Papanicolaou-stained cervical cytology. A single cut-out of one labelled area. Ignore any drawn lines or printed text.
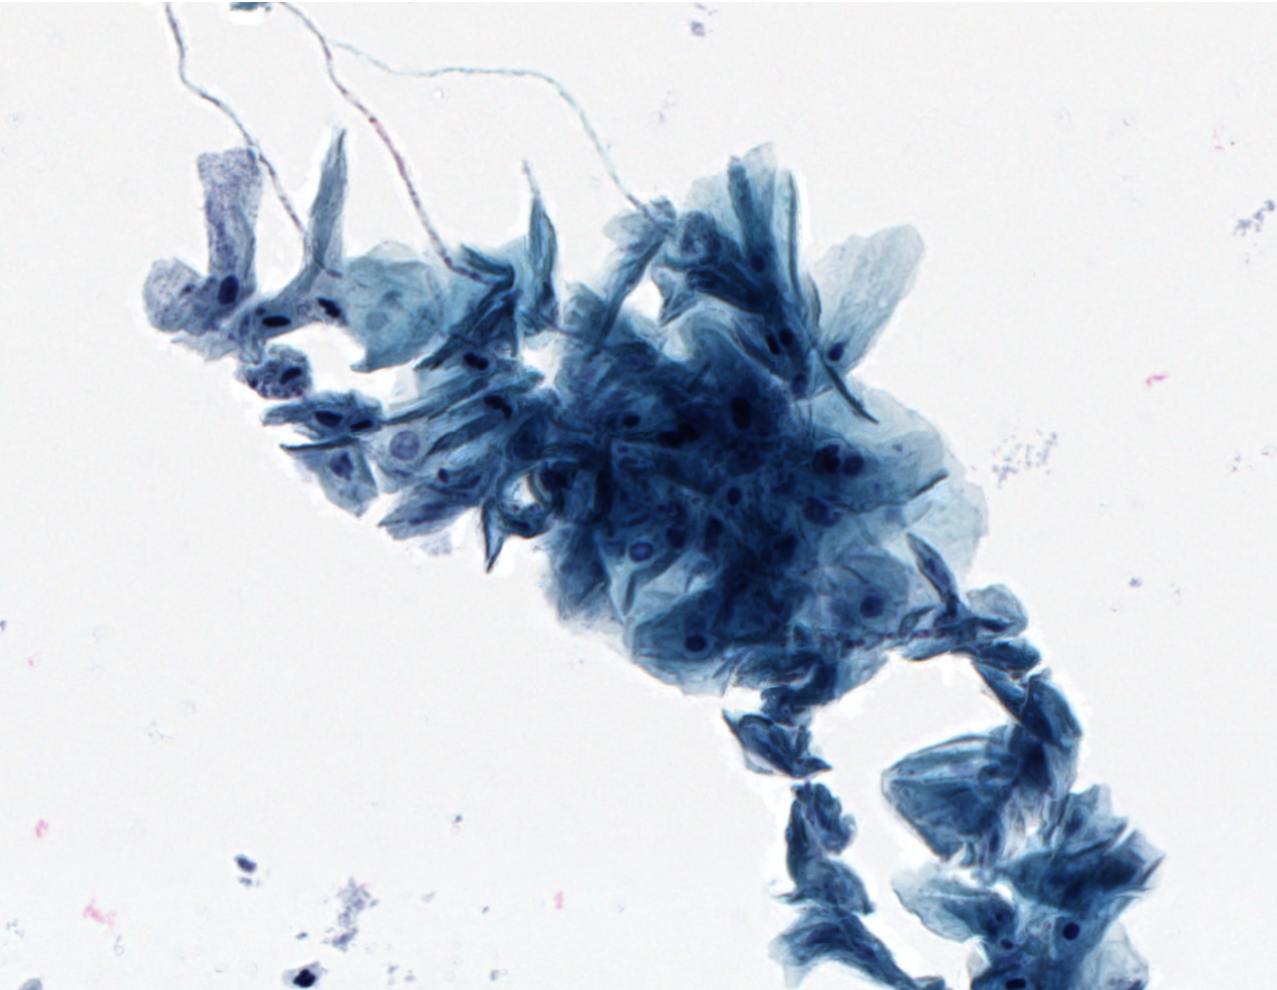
Read as Candida spp.